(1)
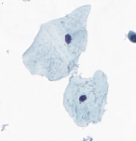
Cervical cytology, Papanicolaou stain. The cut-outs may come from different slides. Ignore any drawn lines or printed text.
Interpretation: superficial squamous cell(s).
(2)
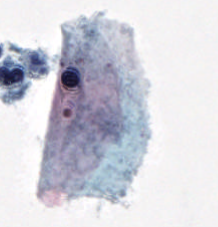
Superficial squamous cell(s). Category: normal cellular component.
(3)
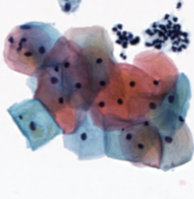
Read as superficial squamous cell(s).
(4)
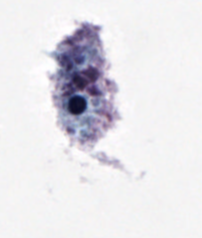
Read as shift in flora suggestive of bacterial vaginosis.
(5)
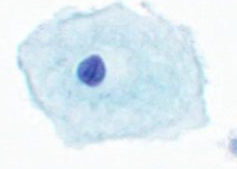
The finding here is intermediate squamous cell(s).